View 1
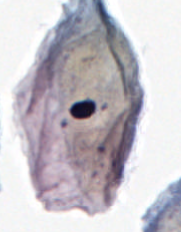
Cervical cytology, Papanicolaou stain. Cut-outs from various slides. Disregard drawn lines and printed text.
Superficial squamous cell(s). Category: normal cellular component.
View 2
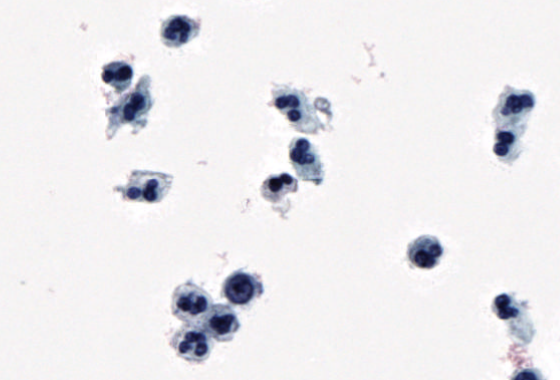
Polymorphonuclear neutrophil(s).
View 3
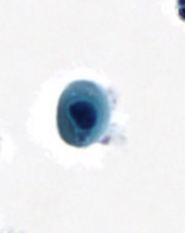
The finding here is squamous metaplasia.
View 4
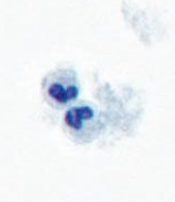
Polymorphonuclear neutrophil(s).
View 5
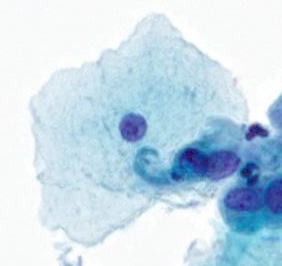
Interpretation: intermediate squamous cell(s).
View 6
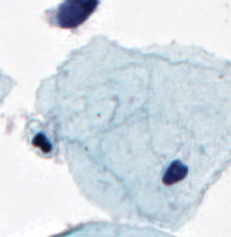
The finding here is intermediate squamous cell(s).